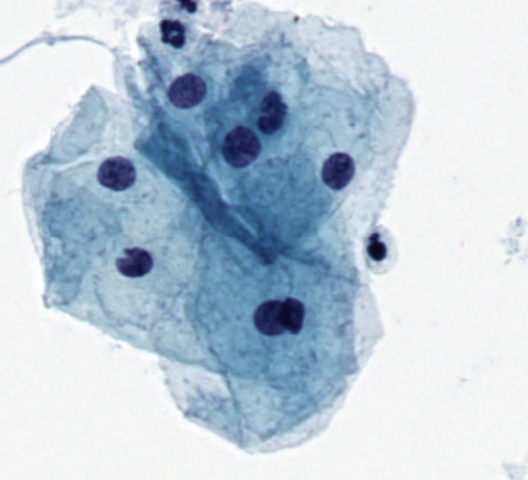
Papanicolaou-stained cervical cytology.
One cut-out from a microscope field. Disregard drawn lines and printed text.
Finding: intermediate squamous cell(s)
Category: normal cellular component